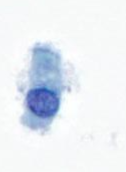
Cervical cytology, Papanicolaou stain.
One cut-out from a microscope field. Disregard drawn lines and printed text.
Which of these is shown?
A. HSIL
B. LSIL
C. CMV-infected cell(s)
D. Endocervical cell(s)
D. Endocervical cell(s)